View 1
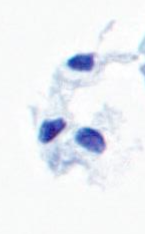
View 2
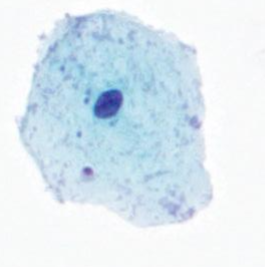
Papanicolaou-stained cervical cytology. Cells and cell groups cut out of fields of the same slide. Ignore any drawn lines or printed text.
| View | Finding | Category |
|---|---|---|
| 1 | endocervical glandular cell(s) | normal cellular component |
| 2 | intermediate squamous cell(s) | normal cellular component |